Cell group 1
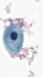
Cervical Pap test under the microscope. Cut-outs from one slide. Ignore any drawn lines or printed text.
The finding here is parabasal cell(s).
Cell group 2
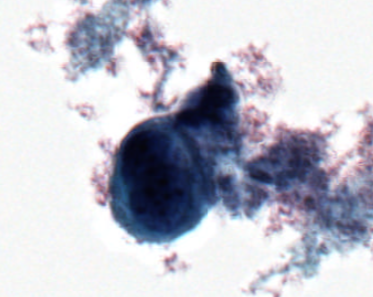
This shows endocervical adenocarcinoma.
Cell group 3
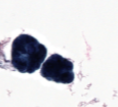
Endocervical adenocarcinoma.
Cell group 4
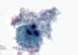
Squamous metaplasia. Category: non-neoplastic finding.
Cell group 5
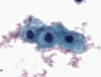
Squamous metaplasia. Category: non-neoplastic finding.